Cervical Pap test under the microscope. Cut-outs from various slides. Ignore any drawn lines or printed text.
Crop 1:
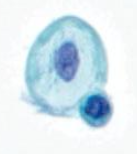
Seen here: squamous metaplasia (category: non-neoplastic finding).
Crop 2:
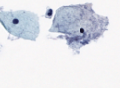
Seen here: Gardnerella vaginalis (shift in flora suggestive of bacterial vaginosis) (category: organism).
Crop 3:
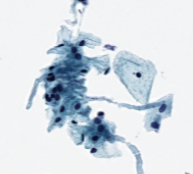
This shows intermediate squamous cell(s).
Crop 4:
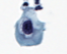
Read as squamous cell(s) with a perinuclear halo.
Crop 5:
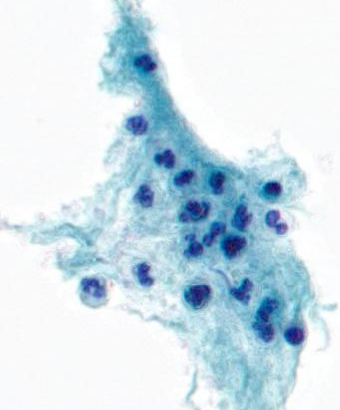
Interpretation: polymorphonuclear neutrophil(s).
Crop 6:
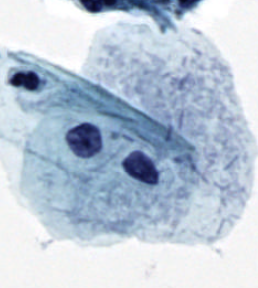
The finding here is intermediate squamous cell(s).